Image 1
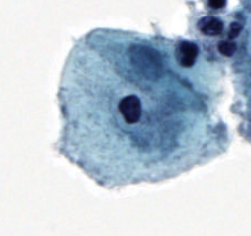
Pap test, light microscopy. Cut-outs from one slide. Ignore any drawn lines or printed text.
Intermediate squamous cell(s). Category: normal cellular component.
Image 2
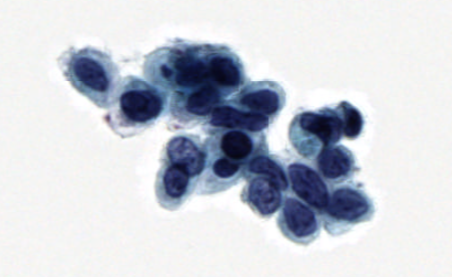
The finding here is HSIL.